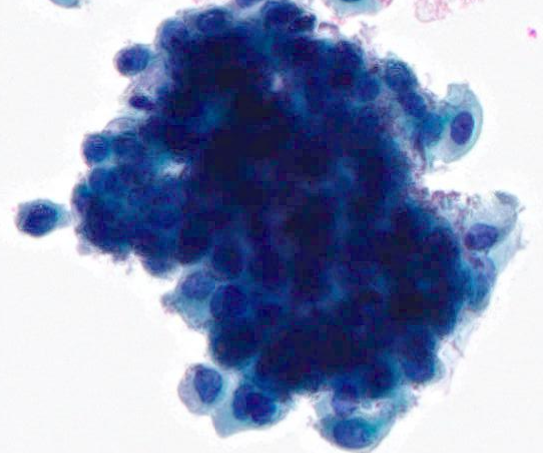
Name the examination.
Papanicolaou-stained cervical cytology.
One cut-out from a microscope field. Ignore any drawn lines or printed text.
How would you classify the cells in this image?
Read as HSIL.